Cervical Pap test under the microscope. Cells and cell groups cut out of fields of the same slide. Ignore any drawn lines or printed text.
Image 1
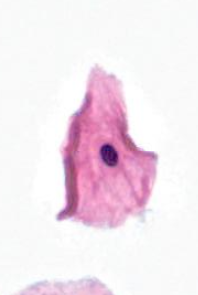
Superficial squamous cell(s).
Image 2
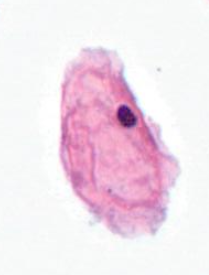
Read as superficial squamous cell(s).
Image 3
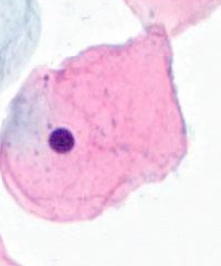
Interpretation: superficial squamous cell(s).
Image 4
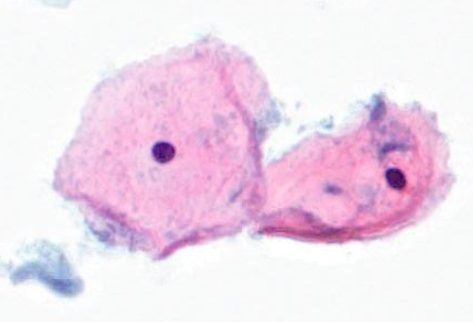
Interpretation: superficial squamous cell(s).
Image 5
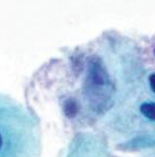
Interpretation: Trichomonas vaginalis.
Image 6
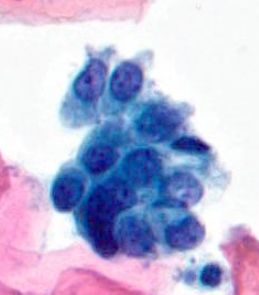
Endocervical cell(s). Category: normal cellular component.